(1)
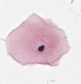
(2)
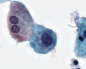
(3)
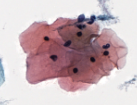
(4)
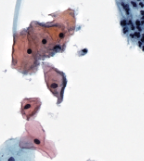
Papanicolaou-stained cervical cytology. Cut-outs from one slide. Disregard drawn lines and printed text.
Image 1: superficial squamous cell(s)
Image 2: atypical squamous cells of undetermined significance (ASC-US)
Image 3: superficial squamous cell(s)
Image 4: superficial squamous cell(s)